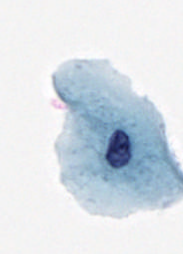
Pap test, light microscopy.
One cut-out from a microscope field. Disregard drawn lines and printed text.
Read as intermediate squamous cell(s).